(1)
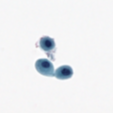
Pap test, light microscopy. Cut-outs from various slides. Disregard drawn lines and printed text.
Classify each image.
The finding here is basal cell(s).
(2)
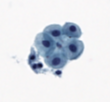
Seen here: squamous metaplasia (category: non-neoplastic finding).
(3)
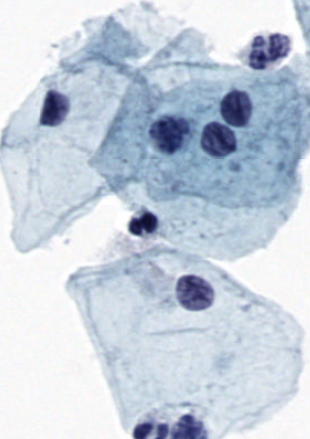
Seen here: intermediate squamous cell(s) (category: normal cellular component).
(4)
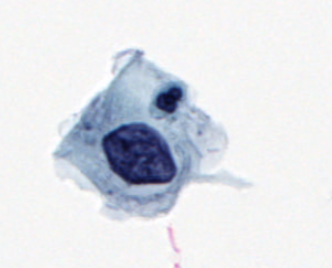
This shows low-grade squamous intraepithelial lesion (LSIL).
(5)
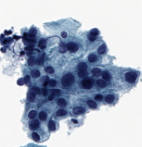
The finding here is low-grade squamous intraepithelial lesion (LSIL).
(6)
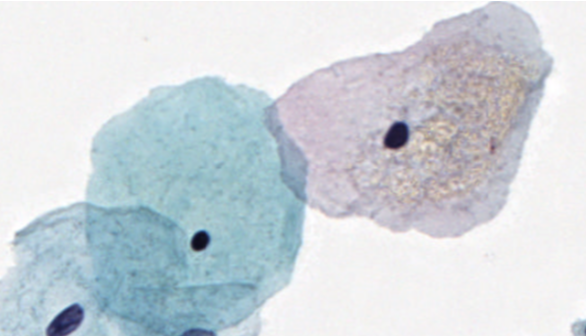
Superficial squamous cell(s).